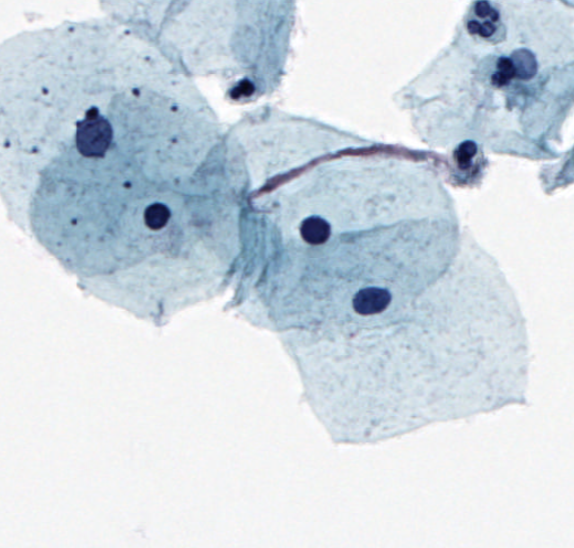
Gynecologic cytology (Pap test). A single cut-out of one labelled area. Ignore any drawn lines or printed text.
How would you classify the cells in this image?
The finding here is intermediate squamous cell(s).